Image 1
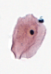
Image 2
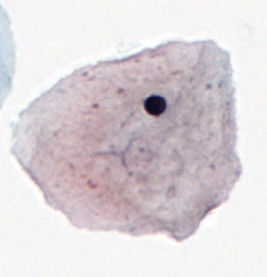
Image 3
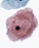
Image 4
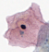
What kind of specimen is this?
Cervical cytology, Papanicolaou stain.
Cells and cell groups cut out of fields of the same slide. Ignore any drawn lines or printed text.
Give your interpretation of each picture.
Image 1: superficial squamous cell(s)
Image 2: superficial squamous cell(s)
Image 3: superficial squamous cell(s)
Image 4: superficial squamous cell(s)